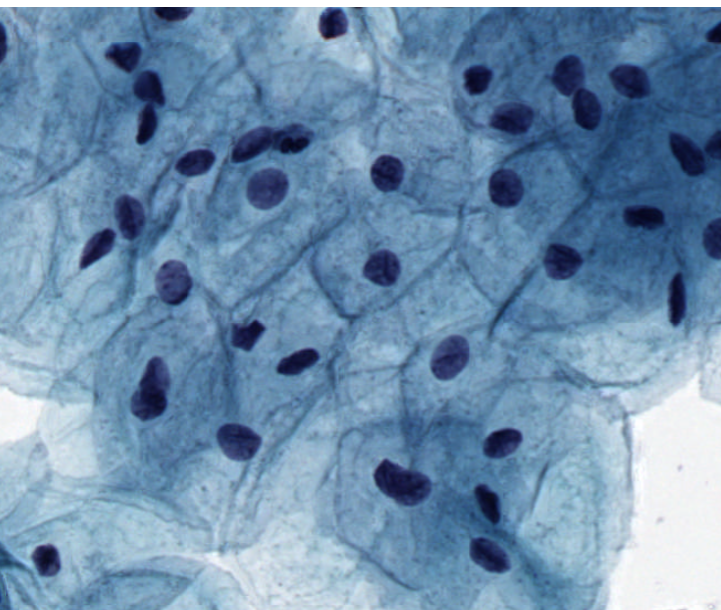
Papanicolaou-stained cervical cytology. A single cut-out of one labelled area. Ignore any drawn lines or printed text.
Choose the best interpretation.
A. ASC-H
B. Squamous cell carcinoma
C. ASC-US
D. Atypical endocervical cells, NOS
C. ASC-US